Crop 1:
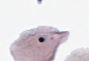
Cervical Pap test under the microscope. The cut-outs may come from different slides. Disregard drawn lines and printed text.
The finding here is superficial squamous cell(s).
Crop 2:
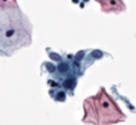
Read as endocervical glandular cell(s).
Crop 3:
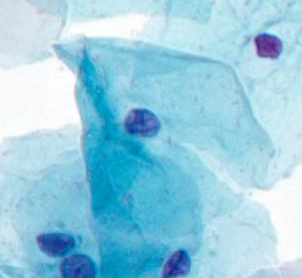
Interpretation: intermediate squamous cell(s).
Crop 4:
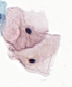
Interpretation: superficial squamous cell(s).